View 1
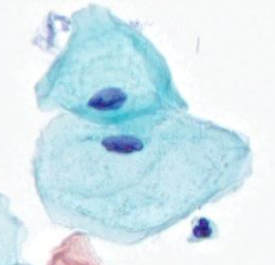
Cervical cytology, Papanicolaou stain.
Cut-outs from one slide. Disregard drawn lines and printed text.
Intermediate squamous cell(s). Category: normal cellular component.
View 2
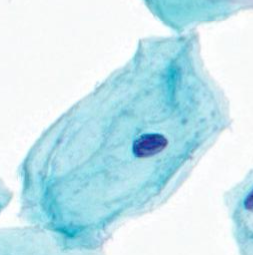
Read as intermediate squamous cell(s).
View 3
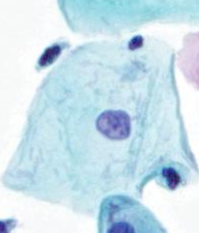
Intermediate squamous cell(s).